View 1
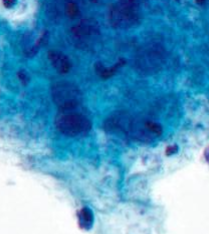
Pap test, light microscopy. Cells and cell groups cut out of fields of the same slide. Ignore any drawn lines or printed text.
Finding: Gardnerella vaginalis (shift in flora suggestive of bacterial vaginosis)
Category: organism
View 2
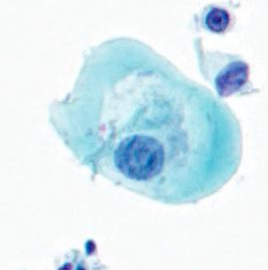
Finding: atypical squamous cells of undetermined significance (ASC-US)
Category: epithelial cell abnormality, squamous